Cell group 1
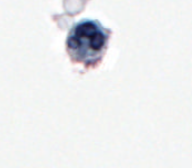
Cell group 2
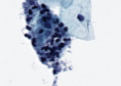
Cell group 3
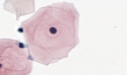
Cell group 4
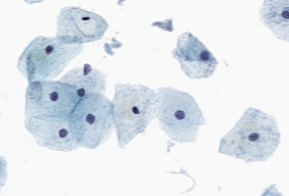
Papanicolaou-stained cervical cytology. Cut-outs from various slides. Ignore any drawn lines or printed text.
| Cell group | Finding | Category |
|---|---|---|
| 1 | polymorphonuclear neutrophil(s) | - |
| 2 | polymorphonuclear neutrophil(s) | - |
| 3 | superficial squamous cell(s) | normal cellular component |
| 4 | intermediate squamous cell(s) | normal cellular component |